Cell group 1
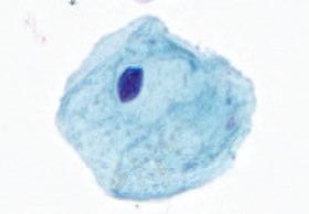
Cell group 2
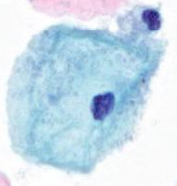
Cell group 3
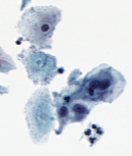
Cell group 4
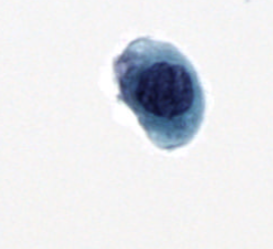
Gynecologic cytology (Pap test).
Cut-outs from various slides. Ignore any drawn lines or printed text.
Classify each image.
Cell group 1: intermediate squamous cell(s)
Cell group 2: intermediate squamous cell(s)
Cell group 3: Gardnerella vaginalis
Cell group 4: ASC-H